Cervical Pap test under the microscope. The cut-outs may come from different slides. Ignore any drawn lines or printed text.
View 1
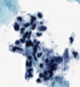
Neutrophil(s).
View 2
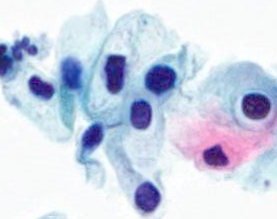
Seen here: LSIL (category: epithelial cell abnormality, squamous).
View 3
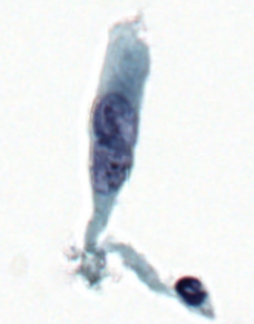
Seen here: endocervical cells with repair (category: non-neoplastic finding).
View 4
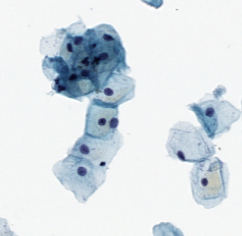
Read as intermediate squamous cell(s).
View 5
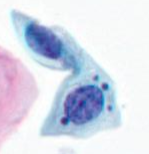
High-grade squamous intraepithelial lesion (HSIL). Category: epithelial cell abnormality, squamous.
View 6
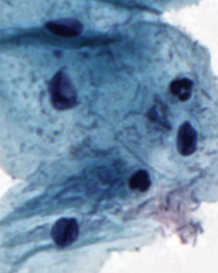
Interpretation: intermediate squamous cell(s).
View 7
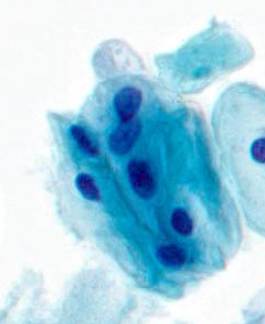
Interpretation: squamous metaplasia.
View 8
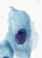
Interpretation: ASC-US.